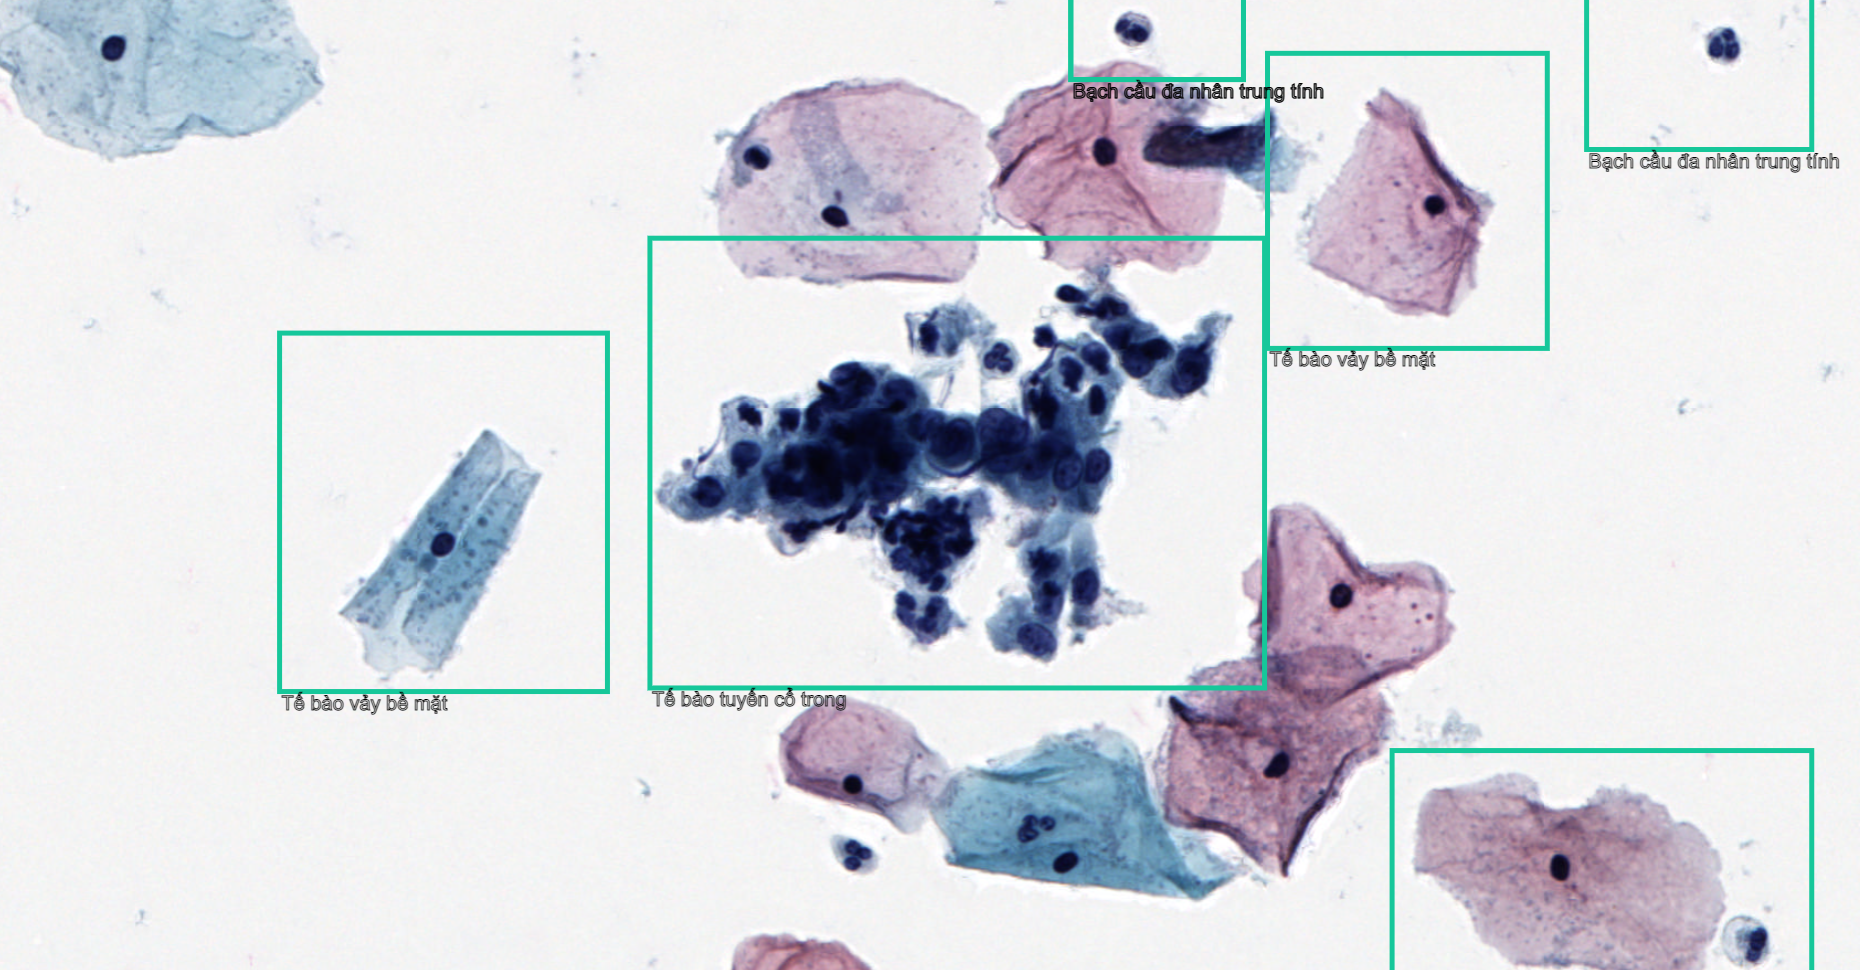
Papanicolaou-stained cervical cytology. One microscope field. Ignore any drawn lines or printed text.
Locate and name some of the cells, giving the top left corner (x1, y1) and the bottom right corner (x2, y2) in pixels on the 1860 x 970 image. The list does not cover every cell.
Superficial squamous cell(s) at x1=280, y1=333, x2=607, y2=692
Endocervical cell(s) at x1=650, y1=238, x2=1265, y2=688
Polymorphonuclear neutrophil(s) at x1=782, y1=796, x2=966, y2=932
Polymorphonuclear neutrophil(s) at x1=900, y1=283, x2=1047, y2=377
Superficial squamous cell(s) at x1=1268, y1=53, x2=1547, y2=348
Polymorphonuclear neutrophil(s) at x1=1587, y1=0, x2=1812, y2=150